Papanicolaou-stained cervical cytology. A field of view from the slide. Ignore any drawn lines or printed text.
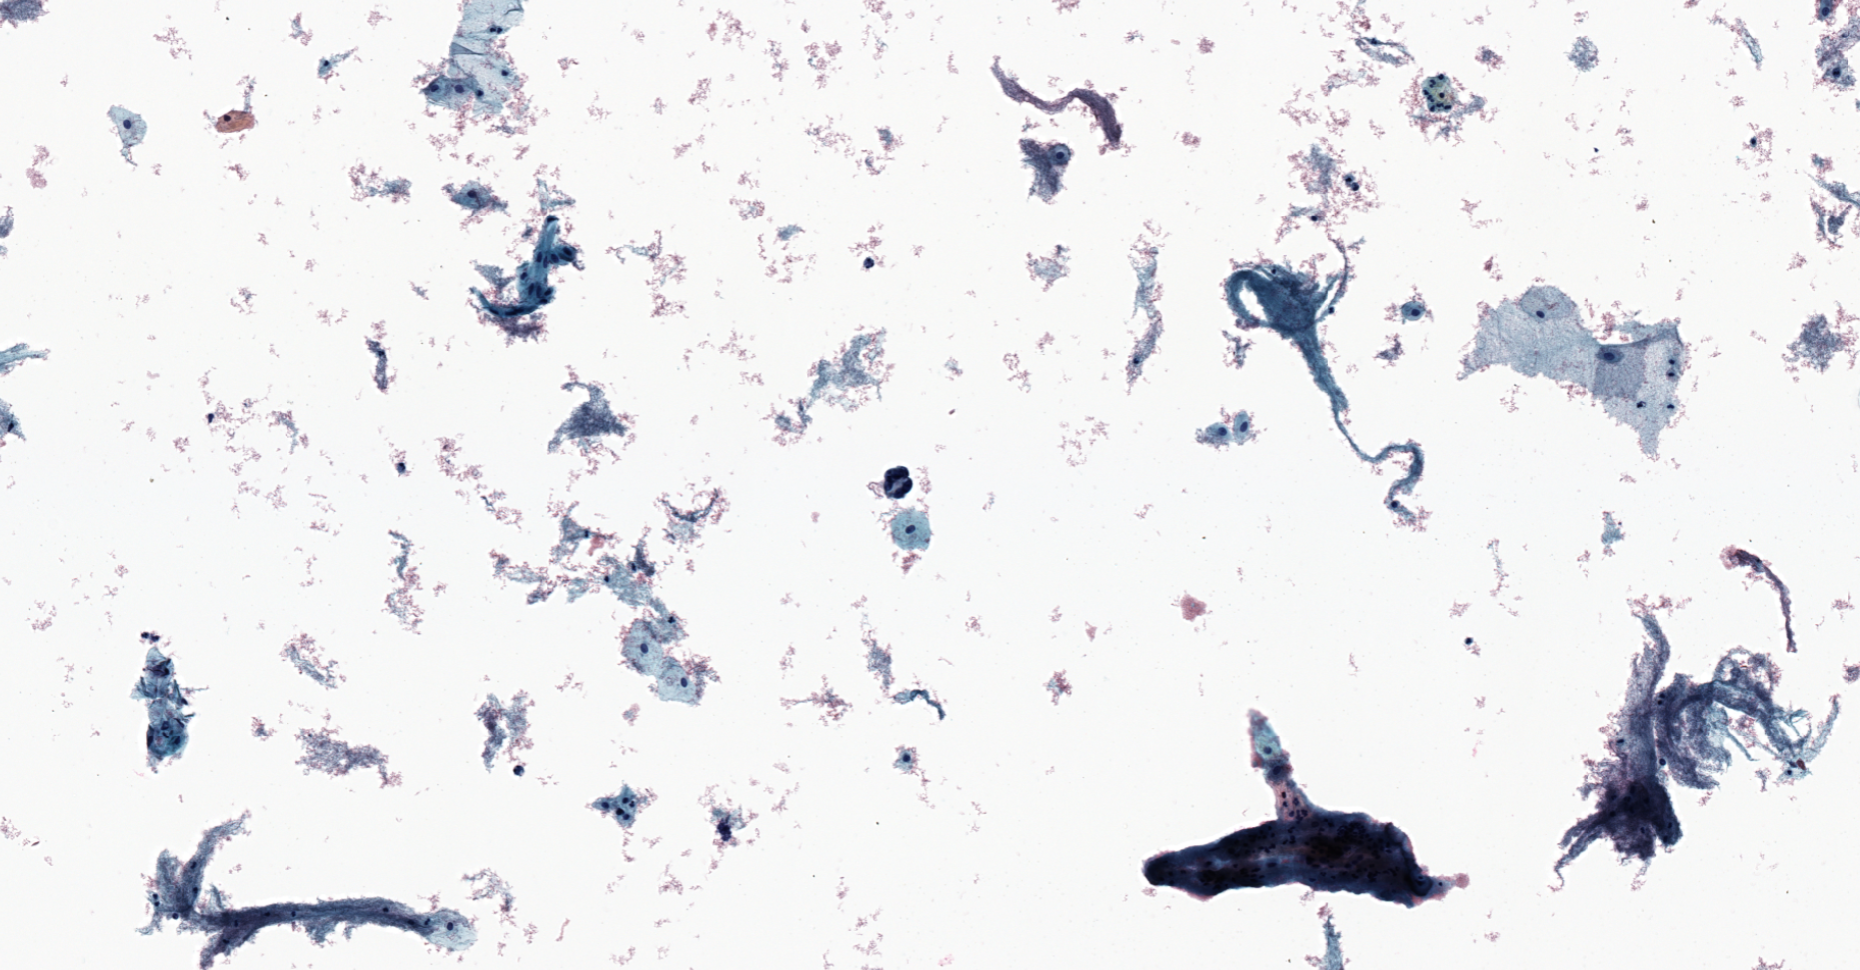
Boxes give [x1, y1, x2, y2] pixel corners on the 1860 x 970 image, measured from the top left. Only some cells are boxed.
- [584, 781, 658, 848]: squamous metaplasia